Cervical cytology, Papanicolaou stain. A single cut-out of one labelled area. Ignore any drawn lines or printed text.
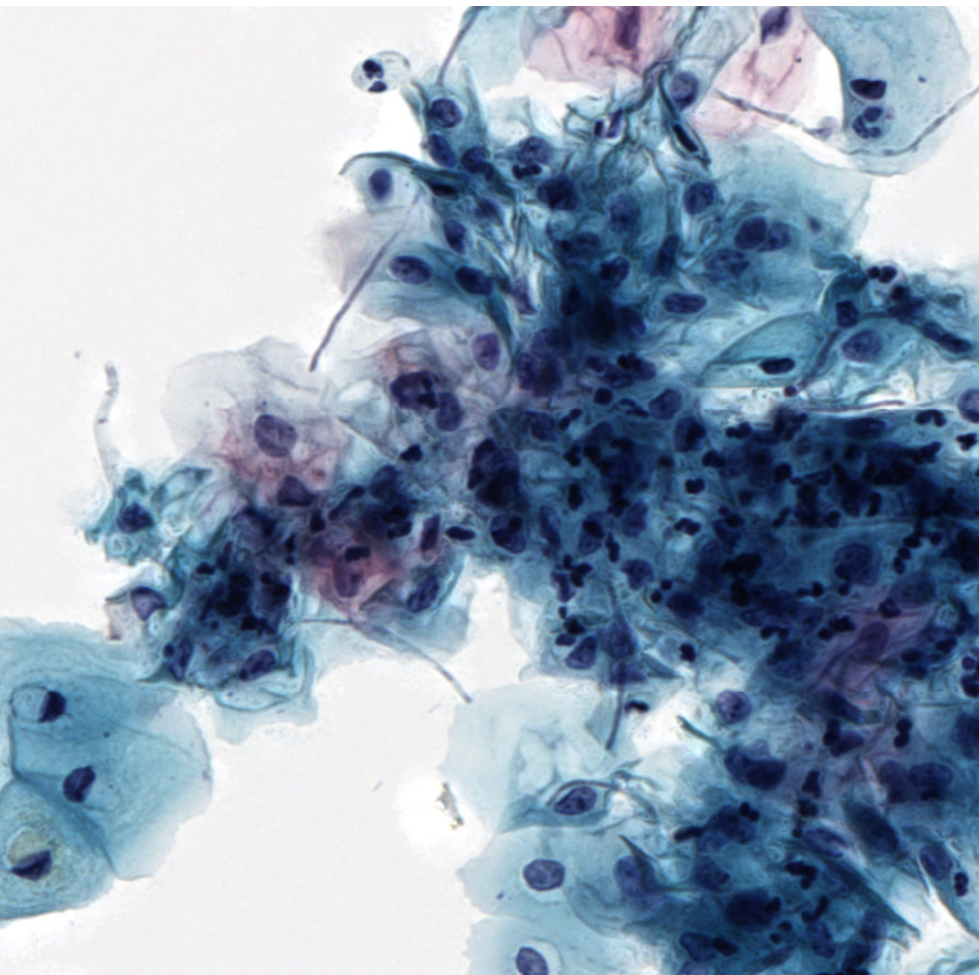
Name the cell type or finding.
Read as Candida spp.